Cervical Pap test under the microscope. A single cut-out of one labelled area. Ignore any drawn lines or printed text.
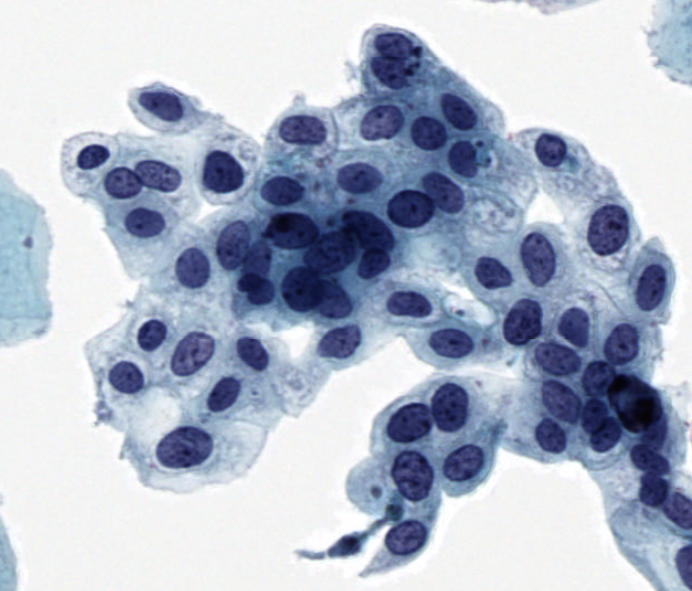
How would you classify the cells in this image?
Read as HSIL.